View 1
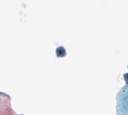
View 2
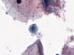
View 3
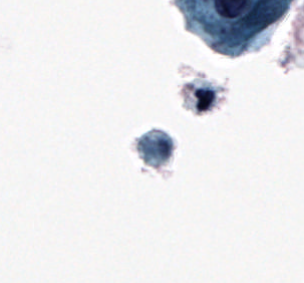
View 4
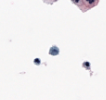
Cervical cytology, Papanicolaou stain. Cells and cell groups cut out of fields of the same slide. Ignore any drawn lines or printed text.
{"view_1": "Trichomonas vaginalis", "view_2": "Trichomonas vaginalis", "view_3": "Trichomonas vaginalis", "view_4": "Trichomonas vaginalis"}